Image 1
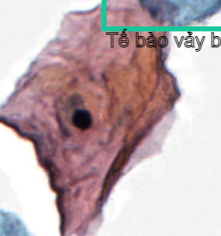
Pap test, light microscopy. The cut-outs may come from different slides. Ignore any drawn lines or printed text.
{"finding": "superficial squamous cell(s)", "category": "normal cellular component"}
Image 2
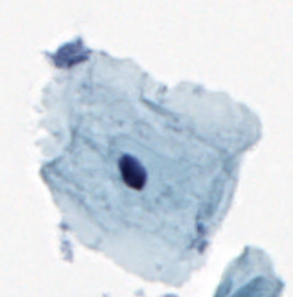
{"finding": "superficial squamous cell(s)", "category": "normal cellular component"}
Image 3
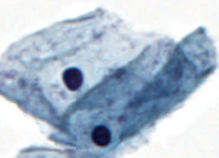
{"finding": "superficial squamous cell(s)", "category": "normal cellular component"}
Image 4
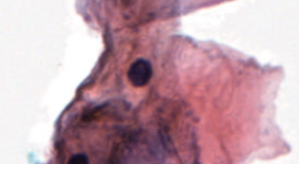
{"finding": "superficial squamous cell(s)", "category": "normal cellular component"}
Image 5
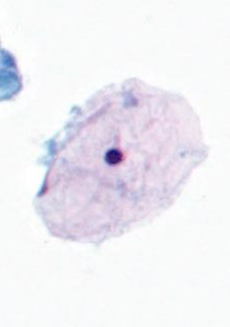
{"finding": "superficial squamous cell(s)", "category": "normal cellular component"}
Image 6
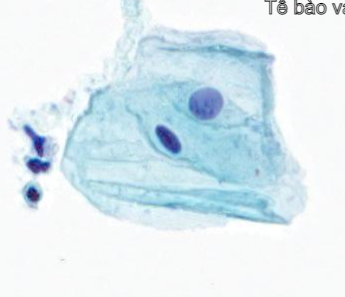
{"finding": "intermediate squamous cell(s)", "category": "normal cellular component"}